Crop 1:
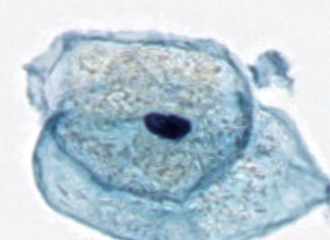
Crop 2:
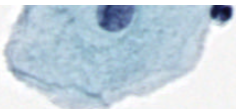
Cervical Pap test under the microscope.
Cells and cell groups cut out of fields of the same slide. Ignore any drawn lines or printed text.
Crop 1: superficial squamous cell(s)
Crop 2: intermediate squamous cell(s)